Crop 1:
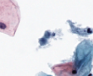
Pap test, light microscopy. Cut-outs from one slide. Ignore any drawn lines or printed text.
Trichomonas vaginalis.
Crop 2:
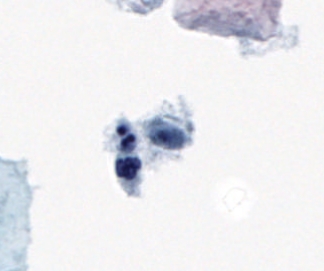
Interpretation: Trichomonas vaginalis.
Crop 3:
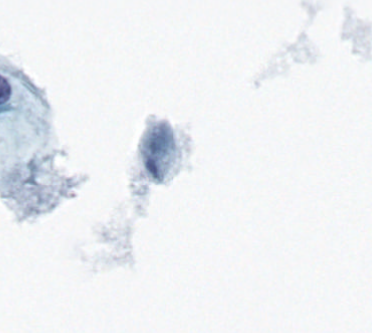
The finding here is Trichomonas vaginalis.
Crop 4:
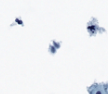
Interpretation: Trichomonas vaginalis.
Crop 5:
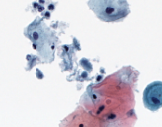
Seen here: Trichomonas vaginalis (category: organism).
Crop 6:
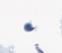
Trichomonas vaginalis.